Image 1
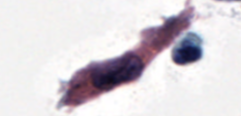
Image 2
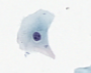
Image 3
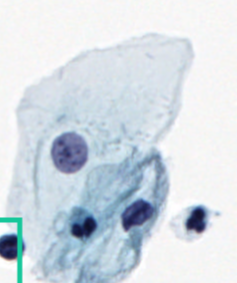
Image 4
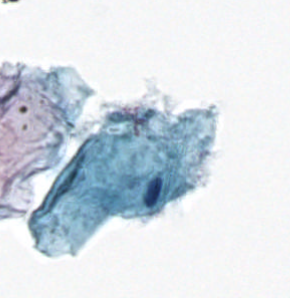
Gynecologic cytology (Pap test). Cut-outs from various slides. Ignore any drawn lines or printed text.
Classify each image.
Image 1: HSIL
Image 2: intermediate squamous cell(s)
Image 3: intermediate squamous cell(s)
Image 4: intermediate squamous cell(s)